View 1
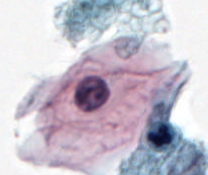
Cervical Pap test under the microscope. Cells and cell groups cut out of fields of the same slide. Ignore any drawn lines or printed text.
Finding: superficial squamous cell(s)
Category: normal cellular component
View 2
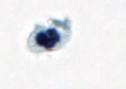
Finding: neutrophil(s)
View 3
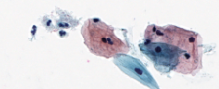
Finding: superficial squamous cell(s)
Category: normal cellular component